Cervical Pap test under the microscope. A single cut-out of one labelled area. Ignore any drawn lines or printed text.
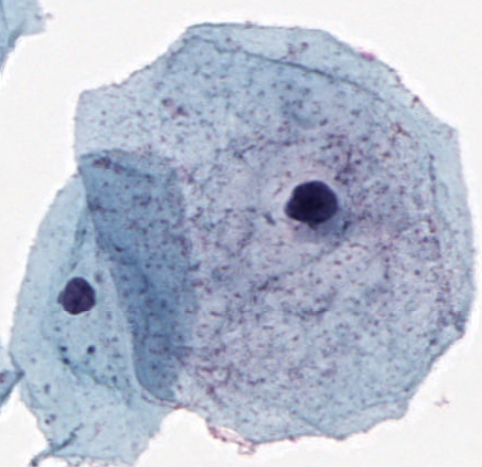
Finding: Gardnerella vaginalis (shift in flora suggestive of bacterial vaginosis)
Category: organism